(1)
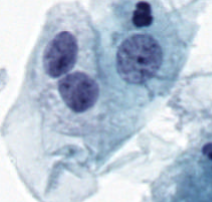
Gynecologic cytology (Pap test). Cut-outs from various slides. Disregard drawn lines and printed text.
Finding: low-grade squamous intraepithelial lesion (LSIL)
Category: epithelial cell abnormality, squamous
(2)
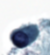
Finding: atypical endocervical cells, not otherwise specified
Category: epithelial cell abnormality, glandular
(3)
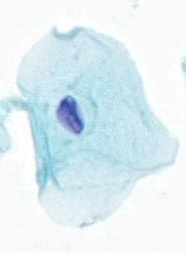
Finding: intermediate squamous cell(s)
Category: normal cellular component
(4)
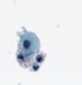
Finding: parabasal cell(s)
Category: normal cellular component
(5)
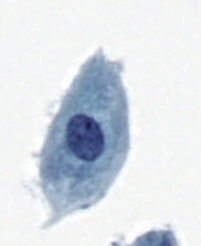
Finding: squamous metaplasia
Category: non-neoplastic finding
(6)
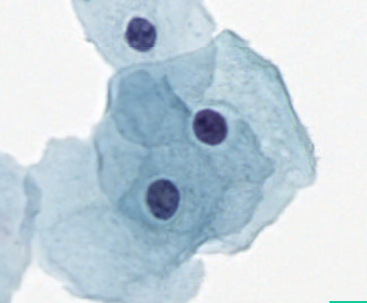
Finding: intermediate squamous cell(s)
Category: normal cellular component
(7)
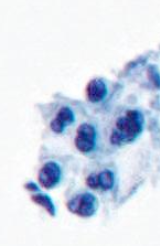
Finding: polymorphonuclear neutrophil(s)
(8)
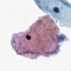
Finding: superficial squamous cell(s)
Category: normal cellular component